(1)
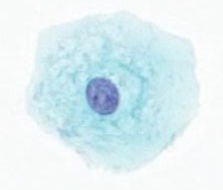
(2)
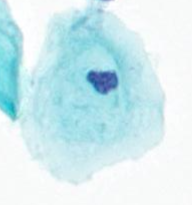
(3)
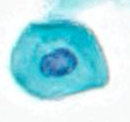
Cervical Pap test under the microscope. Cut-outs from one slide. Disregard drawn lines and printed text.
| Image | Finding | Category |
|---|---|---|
| 1 | intermediate squamous cell(s) | normal cellular component |
| 2 | intermediate squamous cell(s) | normal cellular component |
| 3 | parabasal cell(s) | normal cellular component |